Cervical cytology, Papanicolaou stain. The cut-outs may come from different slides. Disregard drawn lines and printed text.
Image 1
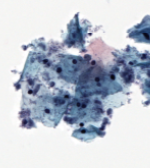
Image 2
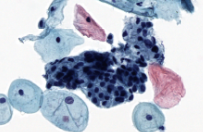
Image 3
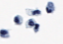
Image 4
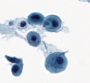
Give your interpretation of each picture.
Image 1: Gardnerella vaginalis (shift in flora suggestive of bacterial vaginosis)
Image 2: endocervical cell(s)
Image 3: neutrophil(s)
Image 4: parabasal cell(s)